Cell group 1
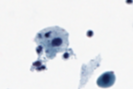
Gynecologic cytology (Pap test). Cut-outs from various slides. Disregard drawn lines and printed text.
Finding: intermediate squamous cell(s)
Category: normal cellular component
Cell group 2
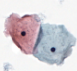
Finding: superficial squamous cell(s)
Category: normal cellular component